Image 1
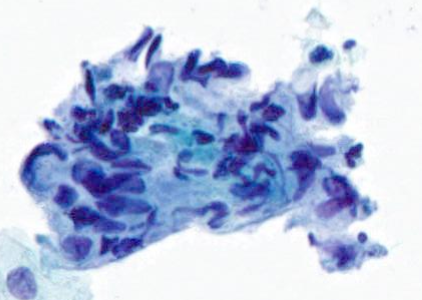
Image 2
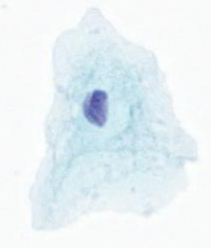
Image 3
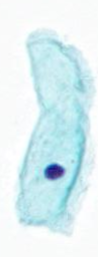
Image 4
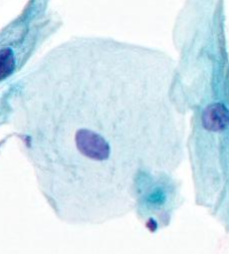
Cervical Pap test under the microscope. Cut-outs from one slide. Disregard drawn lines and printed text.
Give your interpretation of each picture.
Image 1: atypical endocervical cells, not otherwise specified
Image 2: intermediate squamous cell(s)
Image 3: intermediate squamous cell(s)
Image 4: intermediate squamous cell(s)